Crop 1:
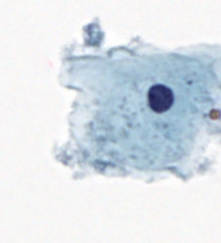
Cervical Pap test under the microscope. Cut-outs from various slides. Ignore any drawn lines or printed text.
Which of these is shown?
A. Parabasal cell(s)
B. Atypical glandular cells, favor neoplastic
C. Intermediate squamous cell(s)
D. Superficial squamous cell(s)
C. Intermediate squamous cell(s)
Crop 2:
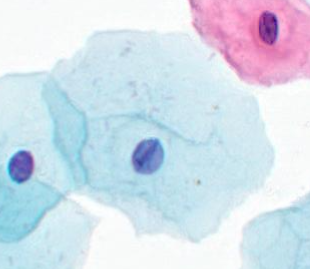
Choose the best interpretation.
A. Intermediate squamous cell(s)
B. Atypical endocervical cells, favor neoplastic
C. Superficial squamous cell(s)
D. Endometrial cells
A. Intermediate squamous cell(s)
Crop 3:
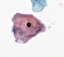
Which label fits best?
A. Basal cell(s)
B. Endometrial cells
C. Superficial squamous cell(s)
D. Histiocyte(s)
C. Superficial squamous cell(s)